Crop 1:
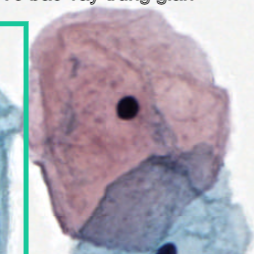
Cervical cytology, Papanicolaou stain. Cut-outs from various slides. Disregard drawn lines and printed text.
{"finding": "superficial squamous cell(s)", "category": "normal cellular component"}
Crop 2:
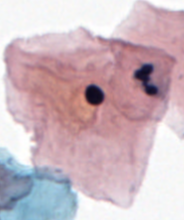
{"finding": "superficial squamous cell(s)", "category": "normal cellular component"}
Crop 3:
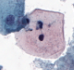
{"finding": "superficial squamous cell(s)", "category": "normal cellular component"}